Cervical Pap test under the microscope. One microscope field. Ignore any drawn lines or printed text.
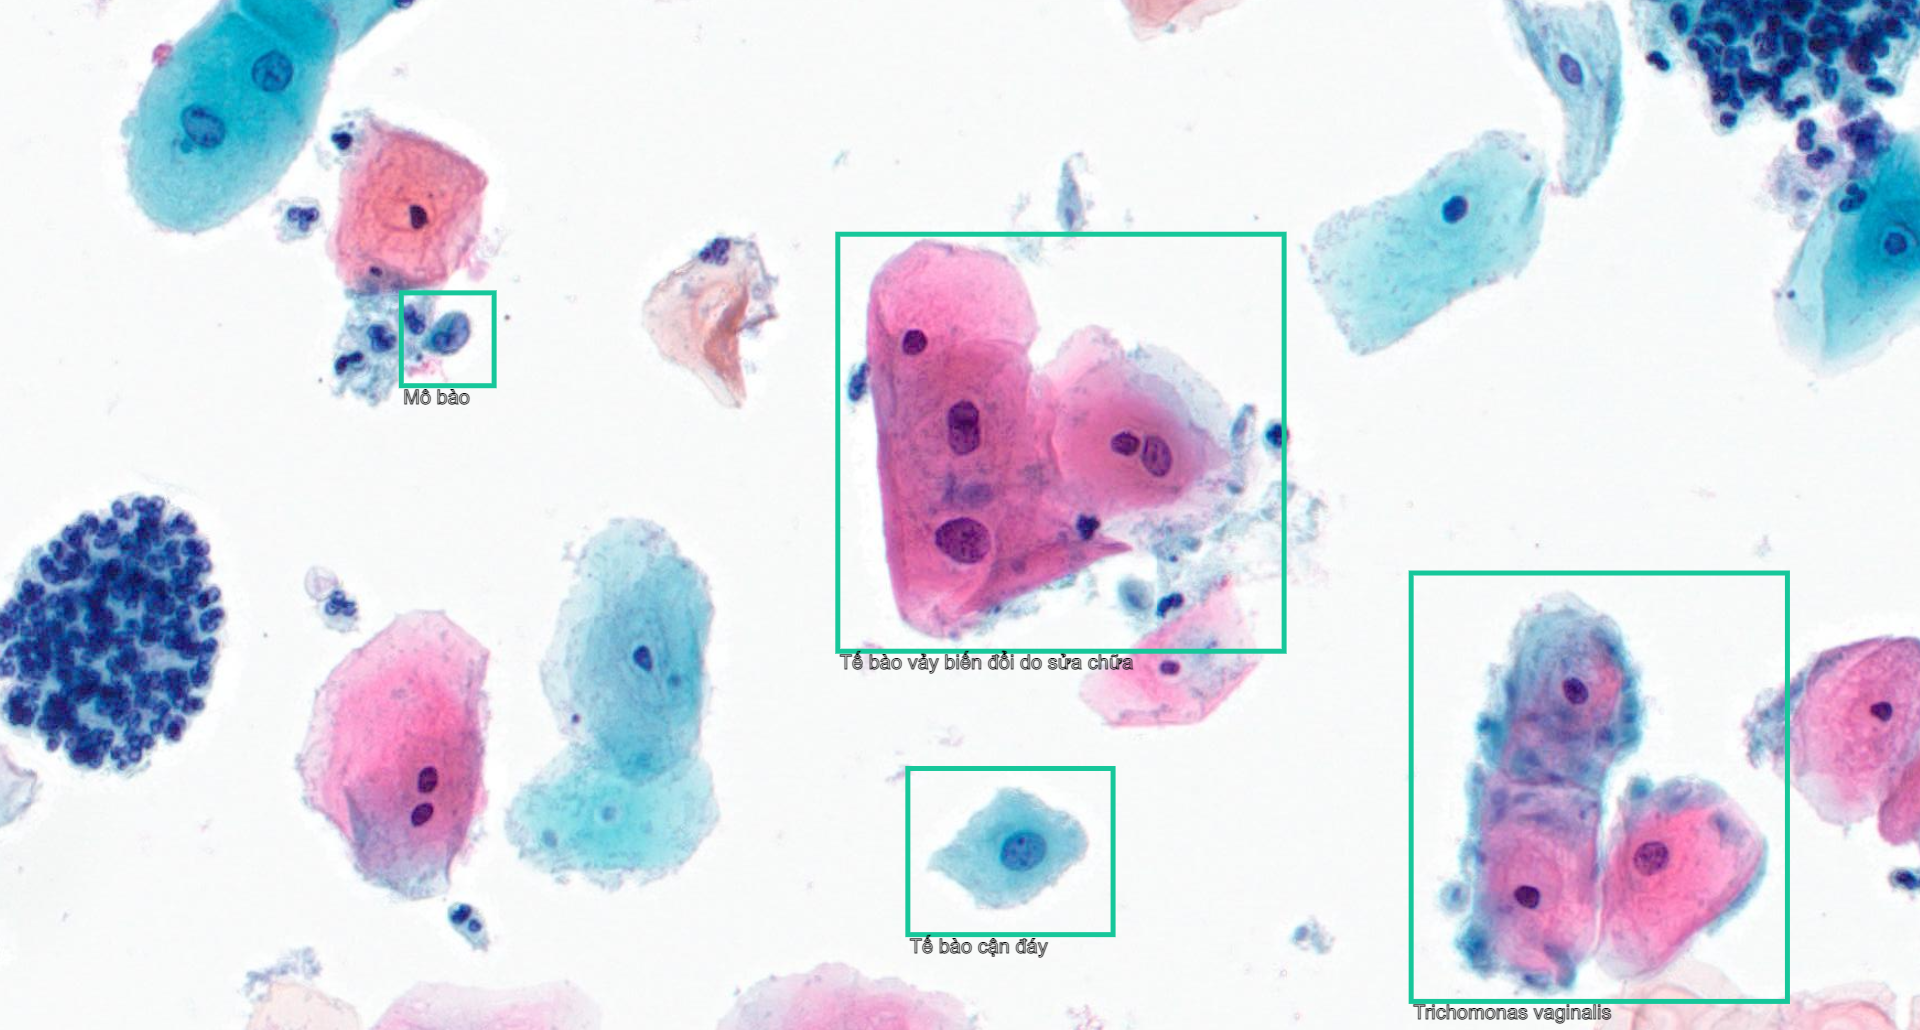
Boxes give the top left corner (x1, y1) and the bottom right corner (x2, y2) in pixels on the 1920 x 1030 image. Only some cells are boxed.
- x1=507, y1=506, x2=745, y2=793: superficial squamous cell(s)
- x1=838, y1=234, x2=1284, y2=651: ASC-US
- x1=908, y1=768, x2=1113, y2=935: squamous metaplasia
- x1=1411, y1=573, x2=1787, y2=1001: Trichomonas vaginalis